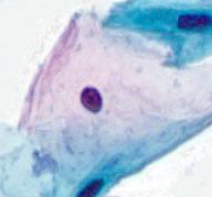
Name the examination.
Gynecologic cytology (Pap test).
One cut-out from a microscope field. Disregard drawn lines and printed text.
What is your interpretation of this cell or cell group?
Superficial squamous cell(s). Category: normal cellular component.